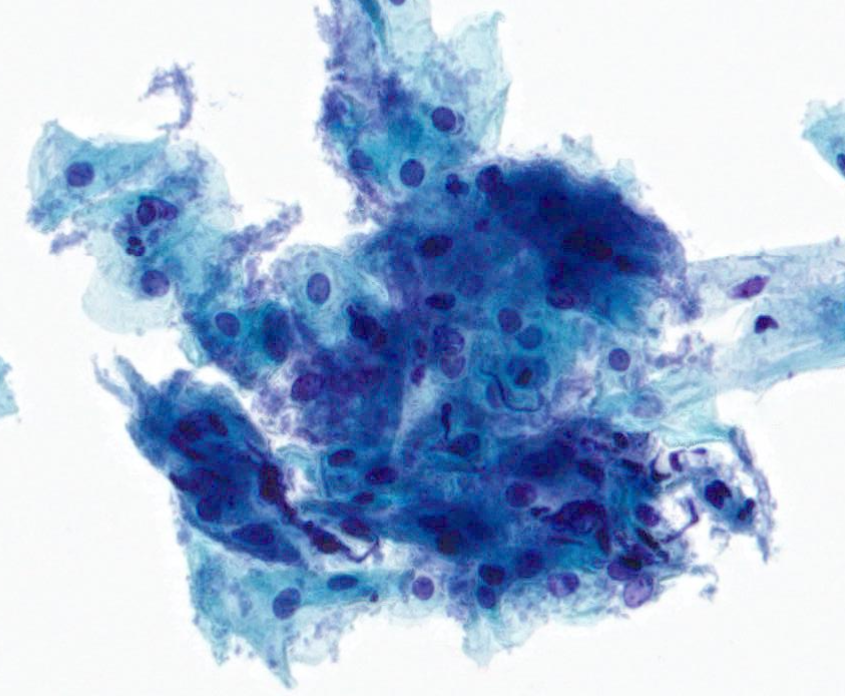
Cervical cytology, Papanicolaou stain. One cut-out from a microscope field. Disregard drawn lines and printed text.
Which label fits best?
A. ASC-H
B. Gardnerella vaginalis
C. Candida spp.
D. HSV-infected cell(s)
B. Gardnerella vaginalis